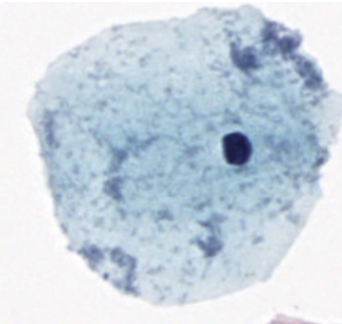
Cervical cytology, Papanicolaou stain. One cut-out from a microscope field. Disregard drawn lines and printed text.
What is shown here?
The finding here is superficial squamous cell(s).